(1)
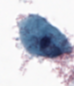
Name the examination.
Gynecologic cytology (Pap test).
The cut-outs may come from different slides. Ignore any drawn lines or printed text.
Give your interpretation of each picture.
Seen here: Gardnerella vaginalis (shift in flora suggestive of bacterial vaginosis) (category: organism).
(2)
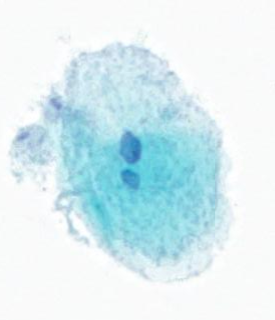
Seen here: Trichomonas vaginalis (category: organism).
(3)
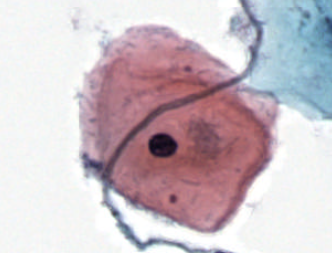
Read as intermediate squamous cell(s).
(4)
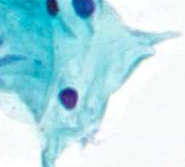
The finding here is ASC-US.
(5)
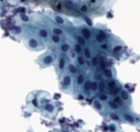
Atypical squamous cells, cannot exclude HSIL (ASC-H). Category: epithelial cell abnormality, squamous.
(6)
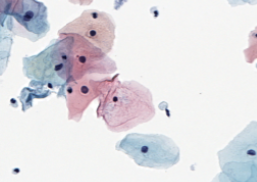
Read as superficial squamous cell(s).
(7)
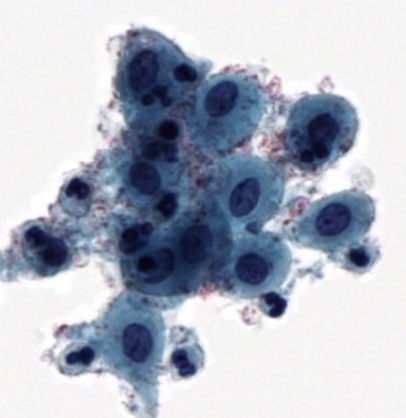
Parabasal cell(s).
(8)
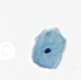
Superficial squamous cell(s). Category: normal cellular component.